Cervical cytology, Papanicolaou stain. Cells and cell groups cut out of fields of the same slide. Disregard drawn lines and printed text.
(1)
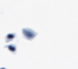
{"finding": "Trichomonas vaginalis", "category": "organism"}
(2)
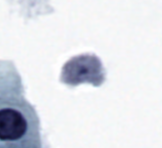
{"finding": "Trichomonas vaginalis", "category": "organism"}
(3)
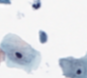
{"finding": "Trichomonas vaginalis", "category": "organism"}
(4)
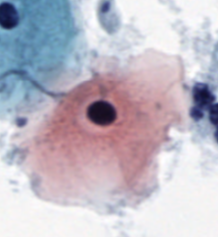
{"finding": "superficial squamous cell(s)", "category": "normal cellular component"}
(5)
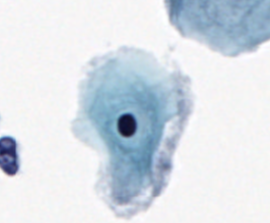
{"finding": "superficial squamous cell(s)", "category": "normal cellular component"}
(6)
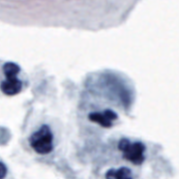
{"finding": "Trichomonas vaginalis", "category": "organism"}